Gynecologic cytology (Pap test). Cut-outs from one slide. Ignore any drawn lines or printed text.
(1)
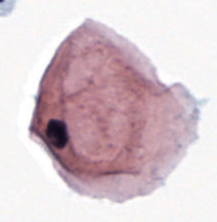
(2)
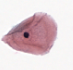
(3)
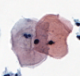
Image 1: superficial squamous cell(s)
Image 2: superficial squamous cell(s)
Image 3: superficial squamous cell(s)